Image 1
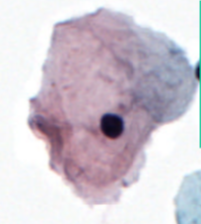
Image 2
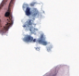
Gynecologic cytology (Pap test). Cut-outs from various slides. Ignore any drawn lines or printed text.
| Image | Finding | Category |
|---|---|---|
| 1 | superficial squamous cell(s) | normal cellular component |
| 2 | Trichomonas vaginalis | organism |